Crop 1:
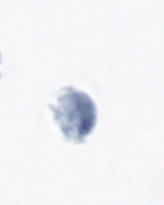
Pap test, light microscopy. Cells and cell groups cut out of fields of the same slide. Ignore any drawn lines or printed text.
Seen here: Trichomonas vaginalis (category: organism).
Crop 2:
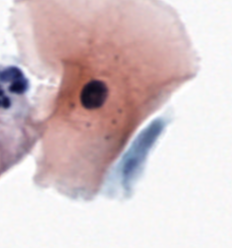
Superficial squamous cell(s).
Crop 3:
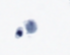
Seen here: Trichomonas vaginalis (category: organism).
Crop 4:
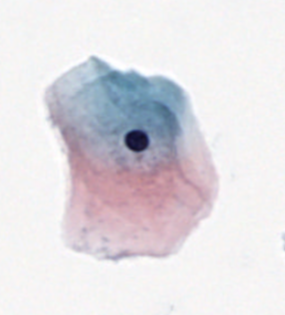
Seen here: superficial squamous cell(s) (category: normal cellular component).
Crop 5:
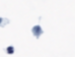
Trichomonas vaginalis. Category: organism.
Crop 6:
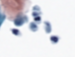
Trichomonas vaginalis.
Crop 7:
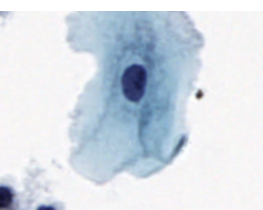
Seen here: intermediate squamous cell(s) (category: normal cellular component).
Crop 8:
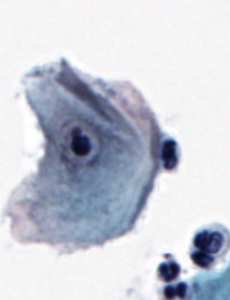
Interpretation: superficial squamous cell(s).